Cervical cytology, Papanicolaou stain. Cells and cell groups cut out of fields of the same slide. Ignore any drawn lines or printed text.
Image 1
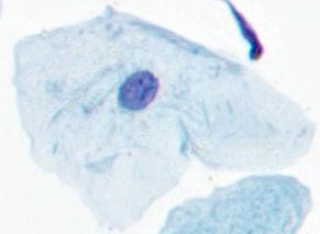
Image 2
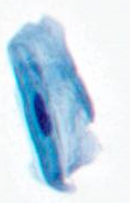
Image 1: intermediate squamous cell(s)
Image 2: superficial squamous cell(s)